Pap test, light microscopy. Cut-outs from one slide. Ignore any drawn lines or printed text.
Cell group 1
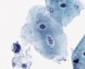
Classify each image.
Squamous cell(s) with a perinuclear halo.
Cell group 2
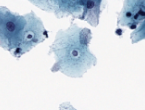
The finding here is squamous cell(s) with a perinuclear halo.
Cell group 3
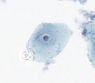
Interpretation: squamous cell(s) with a perinuclear halo.